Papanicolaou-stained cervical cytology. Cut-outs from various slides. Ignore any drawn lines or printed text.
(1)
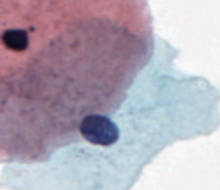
Finding: intermediate squamous cell(s)
Category: normal cellular component
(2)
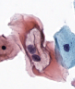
Finding: LSIL
Category: epithelial cell abnormality, squamous
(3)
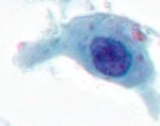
Finding: ASC-H
Category: epithelial cell abnormality, squamous
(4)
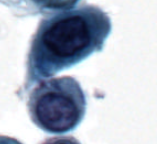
Finding: HSIL
Category: epithelial cell abnormality, squamous